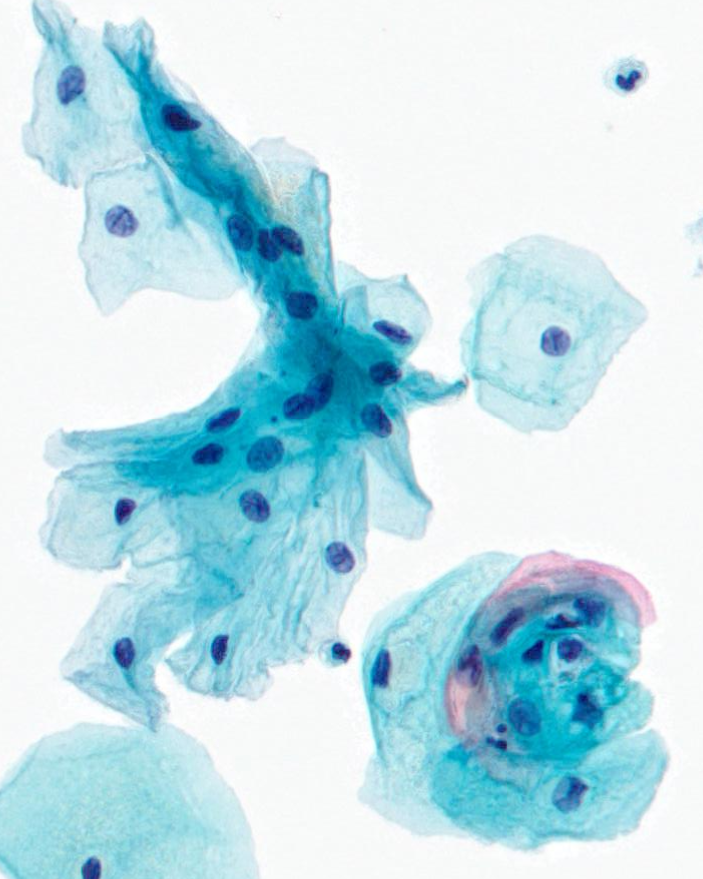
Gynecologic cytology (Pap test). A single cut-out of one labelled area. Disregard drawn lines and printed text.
Intermediate squamous cell(s). Category: normal cellular component.